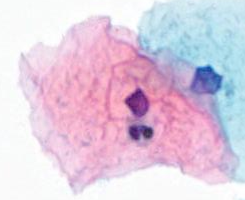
Cervical Pap test under the microscope.
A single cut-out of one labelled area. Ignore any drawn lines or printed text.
Finding: superficial squamous cell(s)
Category: normal cellular component